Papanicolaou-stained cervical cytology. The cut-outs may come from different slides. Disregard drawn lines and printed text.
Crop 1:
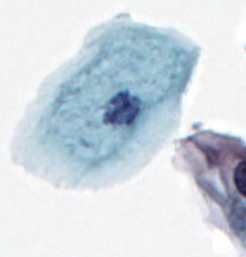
Finding: intermediate squamous cell(s)
Category: normal cellular component
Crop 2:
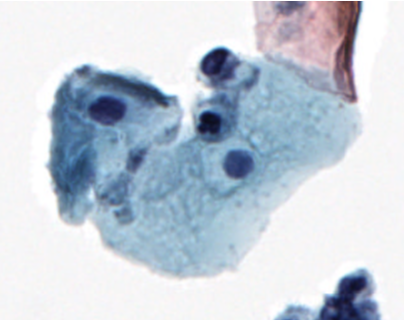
Finding: intermediate squamous cell(s)
Category: normal cellular component
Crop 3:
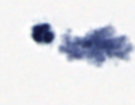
Finding: neutrophil(s)
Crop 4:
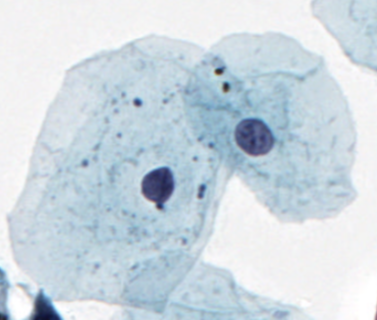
Finding: intermediate squamous cell(s)
Category: normal cellular component